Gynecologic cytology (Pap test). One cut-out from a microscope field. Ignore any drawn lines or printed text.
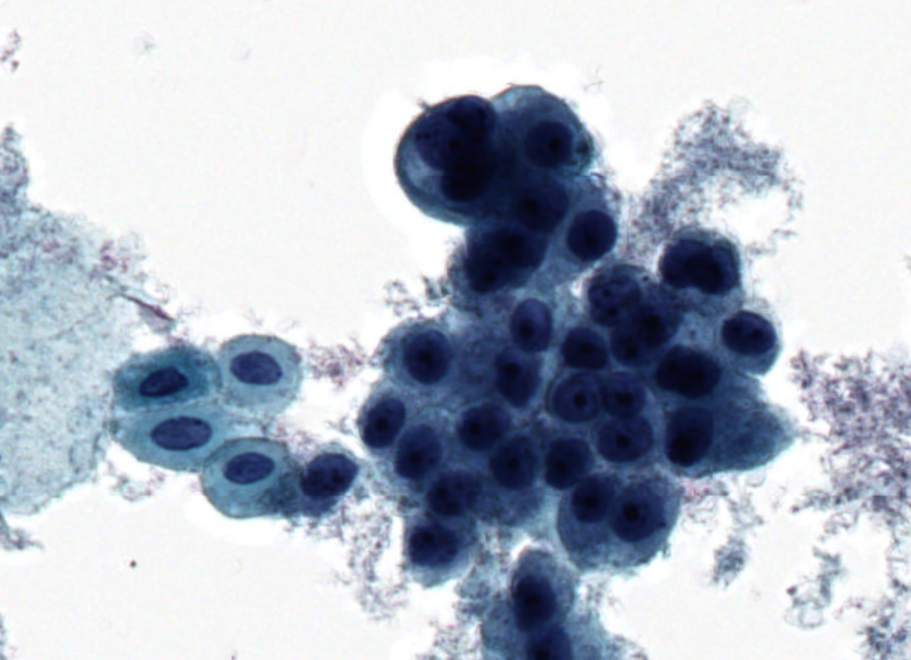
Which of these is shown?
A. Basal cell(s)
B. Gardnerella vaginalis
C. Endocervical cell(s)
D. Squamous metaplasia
D. Squamous metaplasia